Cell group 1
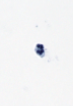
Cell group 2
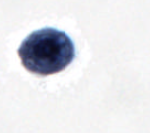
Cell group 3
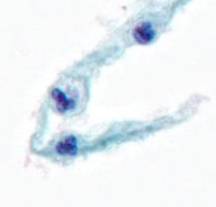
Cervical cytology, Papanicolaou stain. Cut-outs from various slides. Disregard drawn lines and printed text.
{"cell_group_1": "neutrophil(s)", "cell_group_2": "basal cell(s)", "cell_group_3": "neutrophil(s)"}